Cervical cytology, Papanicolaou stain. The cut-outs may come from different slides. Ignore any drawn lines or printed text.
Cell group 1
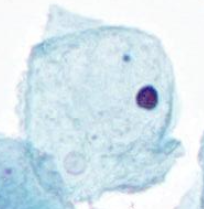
Superficial squamous cell(s).
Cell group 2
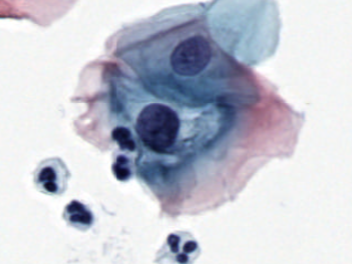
Low-grade squamous intraepithelial lesion (LSIL). Category: epithelial cell abnormality, squamous.
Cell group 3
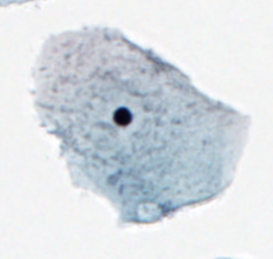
Superficial squamous cell(s).